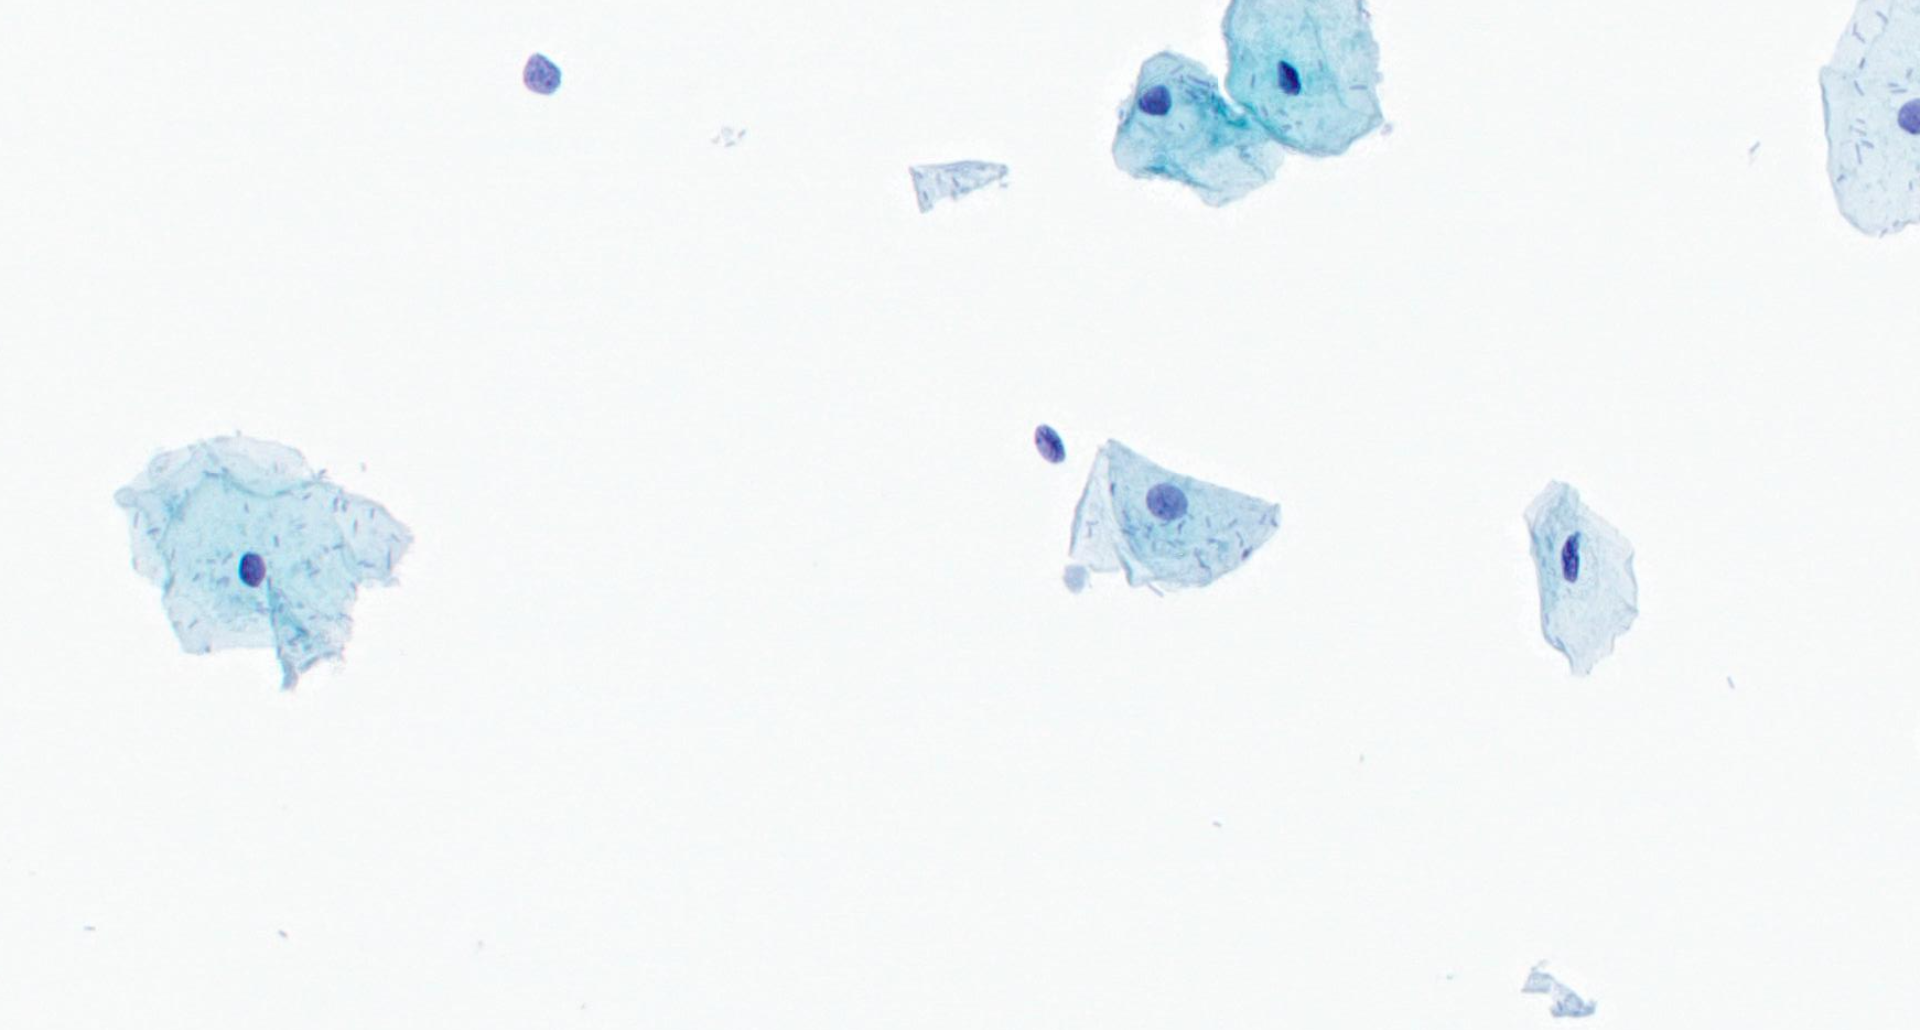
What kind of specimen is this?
Cervical cytology, Papanicolaou stain.
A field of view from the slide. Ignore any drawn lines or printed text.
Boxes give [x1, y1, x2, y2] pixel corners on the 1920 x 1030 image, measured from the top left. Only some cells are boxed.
1. Intermediate squamous cell(s): [102, 425, 466, 726]
2. Lymphocyte(s): [479, 22, 596, 120]
3. Lymphocyte(s): [1016, 405, 1087, 493]
4. Intermediate squamous cell(s): [1029, 420, 1301, 637]
5. Intermediate squamous cell(s): [1068, 38, 1298, 241]
6. Intermediate squamous cell(s): [1478, 441, 1728, 700]